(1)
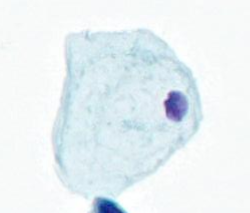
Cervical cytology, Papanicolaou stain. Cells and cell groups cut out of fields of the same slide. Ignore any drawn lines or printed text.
This shows superficial squamous cell(s).
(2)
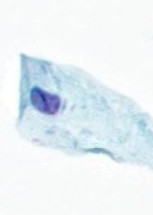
This shows intermediate squamous cell(s).
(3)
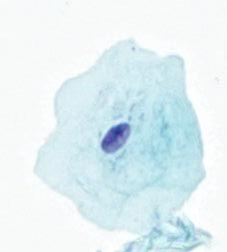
This shows intermediate squamous cell(s).
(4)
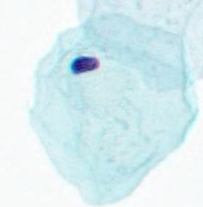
Read as superficial squamous cell(s).